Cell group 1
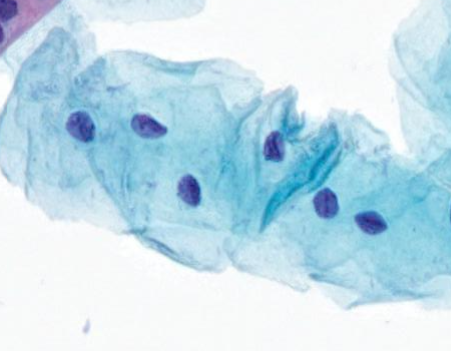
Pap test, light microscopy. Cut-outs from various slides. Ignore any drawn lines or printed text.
Finding: intermediate squamous cell(s)
Category: normal cellular component
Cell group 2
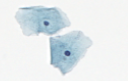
Finding: superficial squamous cell(s)
Category: normal cellular component
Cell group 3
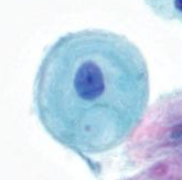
Finding: intermediate squamous cell(s)
Category: normal cellular component
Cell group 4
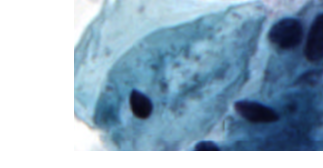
Finding: superficial squamous cell(s)
Category: normal cellular component
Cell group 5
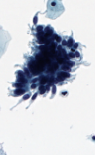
Finding: endocervical glandular cell(s)
Category: normal cellular component